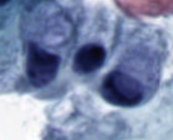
Pap test, light microscopy.
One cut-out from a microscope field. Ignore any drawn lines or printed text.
Seen here: endocervical glandular cell(s) (category: normal cellular component).